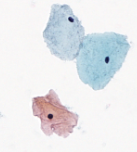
Cervical cytology, Papanicolaou stain.
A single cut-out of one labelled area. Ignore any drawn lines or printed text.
Read as superficial squamous cell(s).